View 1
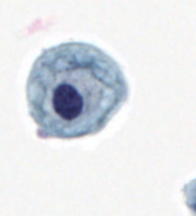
Papanicolaou-stained cervical cytology.
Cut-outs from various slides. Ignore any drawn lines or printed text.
Read as parabasal cell(s).
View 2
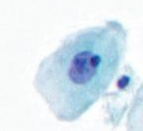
Seen here: ASC-US (category: epithelial cell abnormality, squamous).
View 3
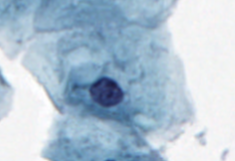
This shows intermediate squamous cell(s).